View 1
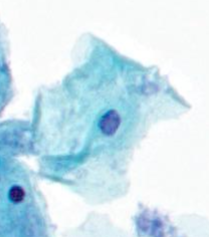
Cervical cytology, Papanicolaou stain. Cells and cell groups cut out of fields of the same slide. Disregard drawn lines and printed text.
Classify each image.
Read as intermediate squamous cell(s).
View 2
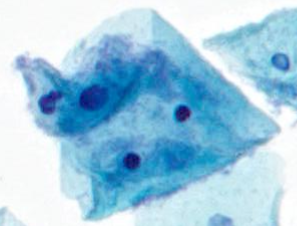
This shows shift in flora suggestive of bacterial vaginosis.
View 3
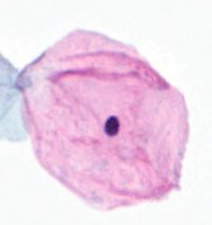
Interpretation: superficial squamous cell(s).
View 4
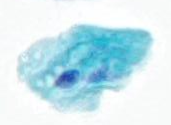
This shows intermediate squamous cell(s).
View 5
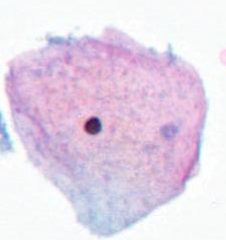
This shows superficial squamous cell(s).
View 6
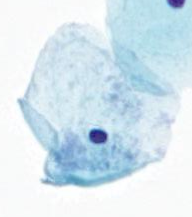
Intermediate squamous cell(s).
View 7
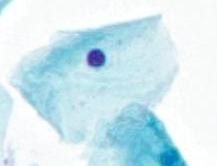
Read as intermediate squamous cell(s).
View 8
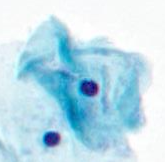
This shows intermediate squamous cell(s).